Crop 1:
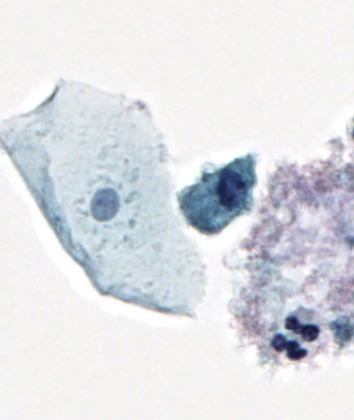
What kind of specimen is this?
Gynecologic cytology (Pap test).
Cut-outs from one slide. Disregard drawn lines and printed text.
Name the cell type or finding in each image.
This shows intermediate squamous cell(s).
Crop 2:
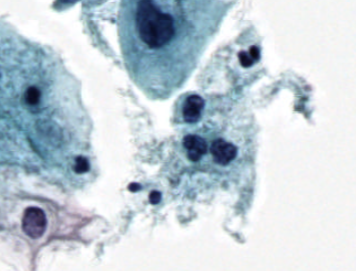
Read as neutrophil(s).
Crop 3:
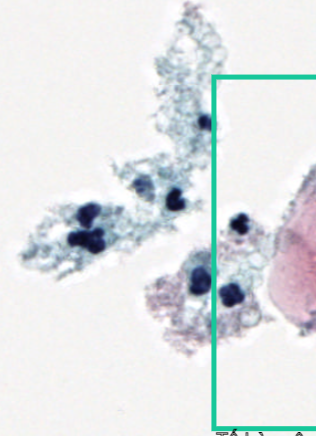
The finding here is neutrophil(s).
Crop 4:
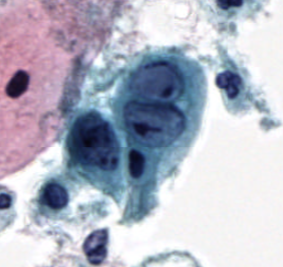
Cellular changes consistent with herpes simplex virus.
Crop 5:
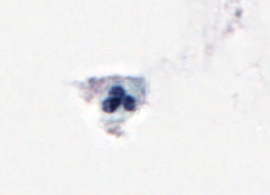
Interpretation: neutrophil(s).
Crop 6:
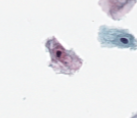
Superficial squamous cell(s).